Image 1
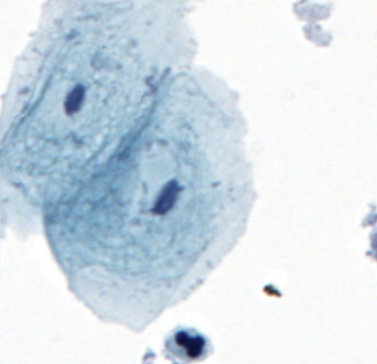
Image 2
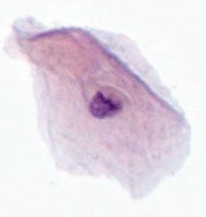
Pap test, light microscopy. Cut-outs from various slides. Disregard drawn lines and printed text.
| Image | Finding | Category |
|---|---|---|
| 1 | superficial squamous cell(s) | normal cellular component |
| 2 | superficial squamous cell(s) | normal cellular component |